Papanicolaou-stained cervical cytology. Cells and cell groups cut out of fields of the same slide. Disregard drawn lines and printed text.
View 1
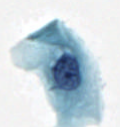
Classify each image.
This shows intermediate squamous cell(s).
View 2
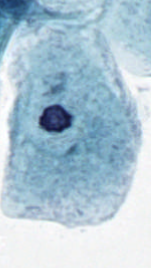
The finding here is intermediate squamous cell(s).
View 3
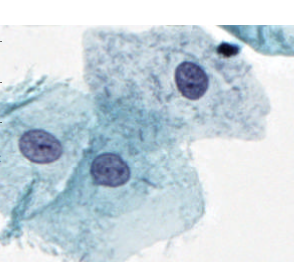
Interpretation: intermediate squamous cell(s).
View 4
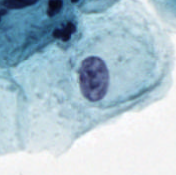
Seen here: intermediate squamous cell(s) (category: normal cellular component).
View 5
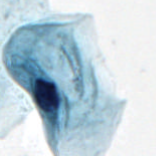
Read as intermediate squamous cell(s).